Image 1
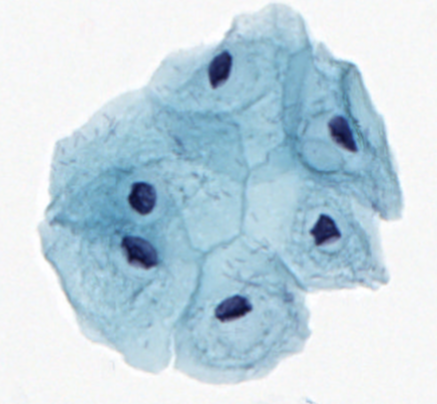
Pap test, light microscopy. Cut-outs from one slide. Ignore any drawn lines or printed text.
Intermediate squamous cell(s).
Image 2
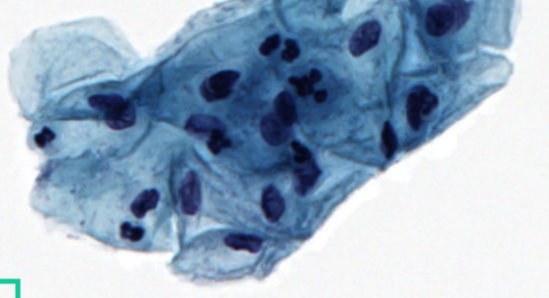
This shows intermediate squamous cell(s).
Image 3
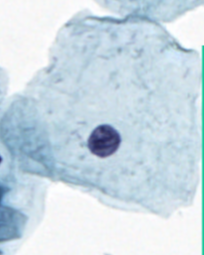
Interpretation: superficial squamous cell(s).
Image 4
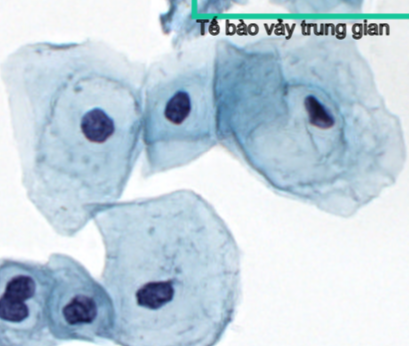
Intermediate squamous cell(s). Category: normal cellular component.
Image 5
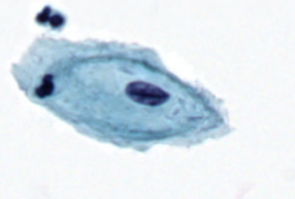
Intermediate squamous cell(s). Category: normal cellular component.